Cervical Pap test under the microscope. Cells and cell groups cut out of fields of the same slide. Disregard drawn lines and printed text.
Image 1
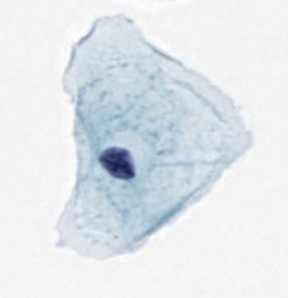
Finding: intermediate squamous cell(s)
Category: normal cellular component
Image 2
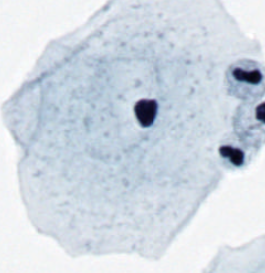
Finding: superficial squamous cell(s)
Category: normal cellular component
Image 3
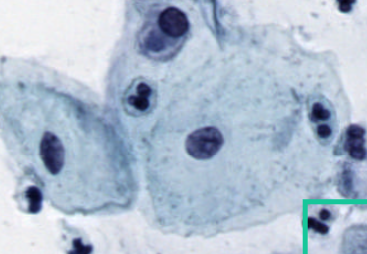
Finding: intermediate squamous cell(s)
Category: normal cellular component
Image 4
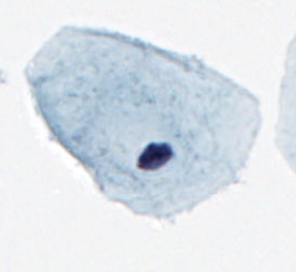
Finding: superficial squamous cell(s)
Category: normal cellular component
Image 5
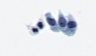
Finding: endocervical cell(s)
Category: normal cellular component